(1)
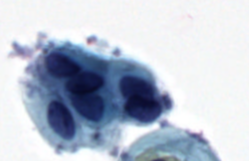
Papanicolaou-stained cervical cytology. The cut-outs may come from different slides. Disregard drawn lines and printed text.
The finding here is ASC-H.
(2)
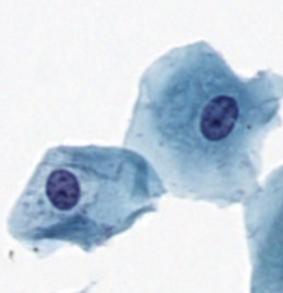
Intermediate squamous cell(s). Category: normal cellular component.
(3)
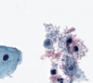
Seen here: Trichomonas vaginalis (category: organism).
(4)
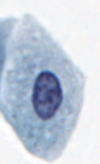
Seen here: squamous metaplasia (category: non-neoplastic finding).
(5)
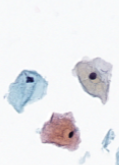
Seen here: superficial squamous cell(s) (category: normal cellular component).